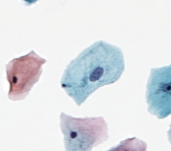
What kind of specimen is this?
Pap test, light microscopy.
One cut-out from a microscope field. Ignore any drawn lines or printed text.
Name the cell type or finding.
Intermediate squamous cell(s).